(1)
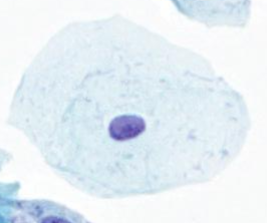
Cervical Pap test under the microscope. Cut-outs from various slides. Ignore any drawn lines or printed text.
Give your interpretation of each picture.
The finding here is ASC-US.
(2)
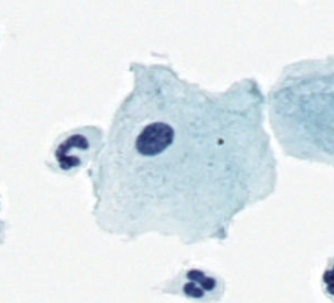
The finding here is intermediate squamous cell(s).